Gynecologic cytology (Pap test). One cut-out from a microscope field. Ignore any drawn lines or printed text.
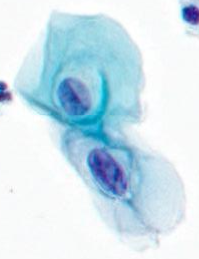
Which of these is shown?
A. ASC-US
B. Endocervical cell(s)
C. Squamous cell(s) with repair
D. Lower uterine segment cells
A. ASC-US